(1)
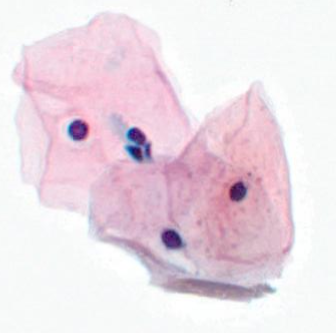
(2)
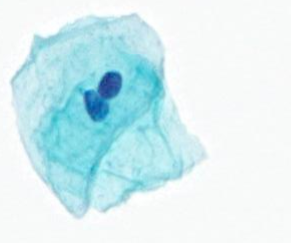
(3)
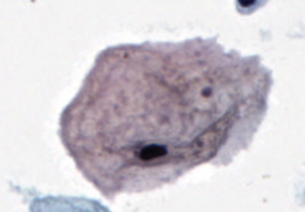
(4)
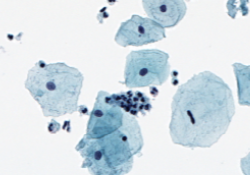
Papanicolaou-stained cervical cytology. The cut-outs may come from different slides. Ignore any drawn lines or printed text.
Image 1: superficial squamous cell(s)
Image 2: intermediate squamous cell(s)
Image 3: superficial squamous cell(s)
Image 4: intermediate squamous cell(s)